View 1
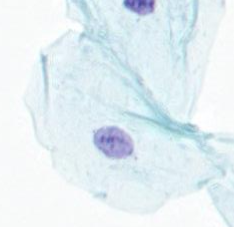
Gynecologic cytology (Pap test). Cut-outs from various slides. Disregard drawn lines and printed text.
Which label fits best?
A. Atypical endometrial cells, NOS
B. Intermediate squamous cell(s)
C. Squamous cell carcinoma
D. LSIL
B. Intermediate squamous cell(s)
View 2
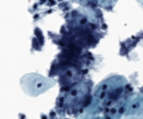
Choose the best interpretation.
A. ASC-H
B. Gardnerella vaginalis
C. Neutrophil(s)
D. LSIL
B. Gardnerella vaginalis